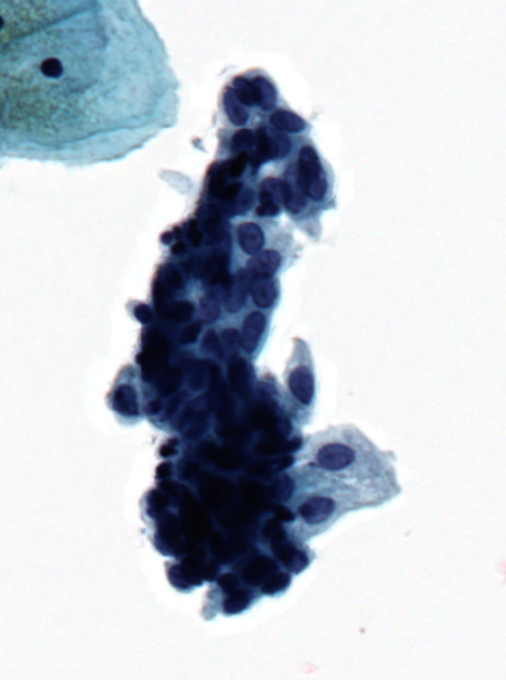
Cervical Pap test under the microscope.
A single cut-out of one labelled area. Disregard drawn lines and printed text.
This shows endometrial cells.